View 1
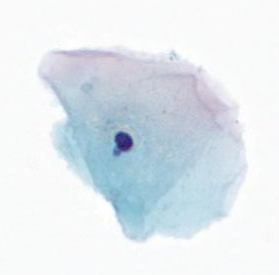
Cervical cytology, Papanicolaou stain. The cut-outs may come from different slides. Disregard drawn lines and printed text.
The finding here is superficial squamous cell(s).
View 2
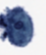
Read as shift in flora suggestive of bacterial vaginosis.
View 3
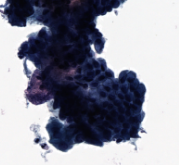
Endocervical glandular cell(s). Category: normal cellular component.
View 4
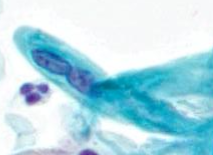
Interpretation: squamous metaplasia.
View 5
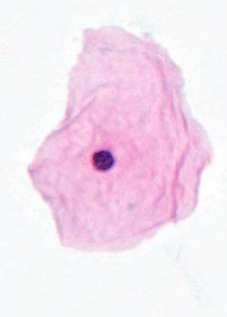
This shows superficial squamous cell(s).
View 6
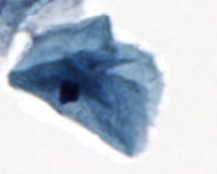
Interpretation: superficial squamous cell(s).